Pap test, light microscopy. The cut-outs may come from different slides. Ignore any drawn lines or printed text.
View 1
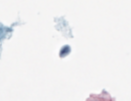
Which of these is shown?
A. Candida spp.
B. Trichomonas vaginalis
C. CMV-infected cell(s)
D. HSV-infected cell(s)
B. Trichomonas vaginalis
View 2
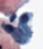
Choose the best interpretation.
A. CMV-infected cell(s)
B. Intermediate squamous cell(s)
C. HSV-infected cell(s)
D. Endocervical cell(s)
D. Endocervical cell(s)
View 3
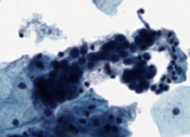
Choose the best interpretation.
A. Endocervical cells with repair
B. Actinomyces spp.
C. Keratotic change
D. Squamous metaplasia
D. Squamous metaplasia